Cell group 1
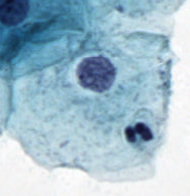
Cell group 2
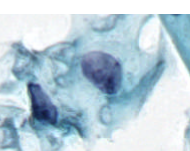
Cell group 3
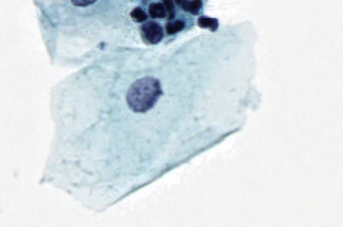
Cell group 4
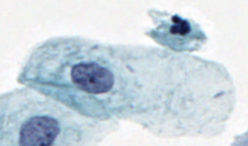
Cervical cytology, Papanicolaou stain.
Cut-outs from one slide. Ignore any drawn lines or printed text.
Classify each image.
Cell group 1: intermediate squamous cell(s)
Cell group 2: intermediate squamous cell(s)
Cell group 3: intermediate squamous cell(s)
Cell group 4: intermediate squamous cell(s)